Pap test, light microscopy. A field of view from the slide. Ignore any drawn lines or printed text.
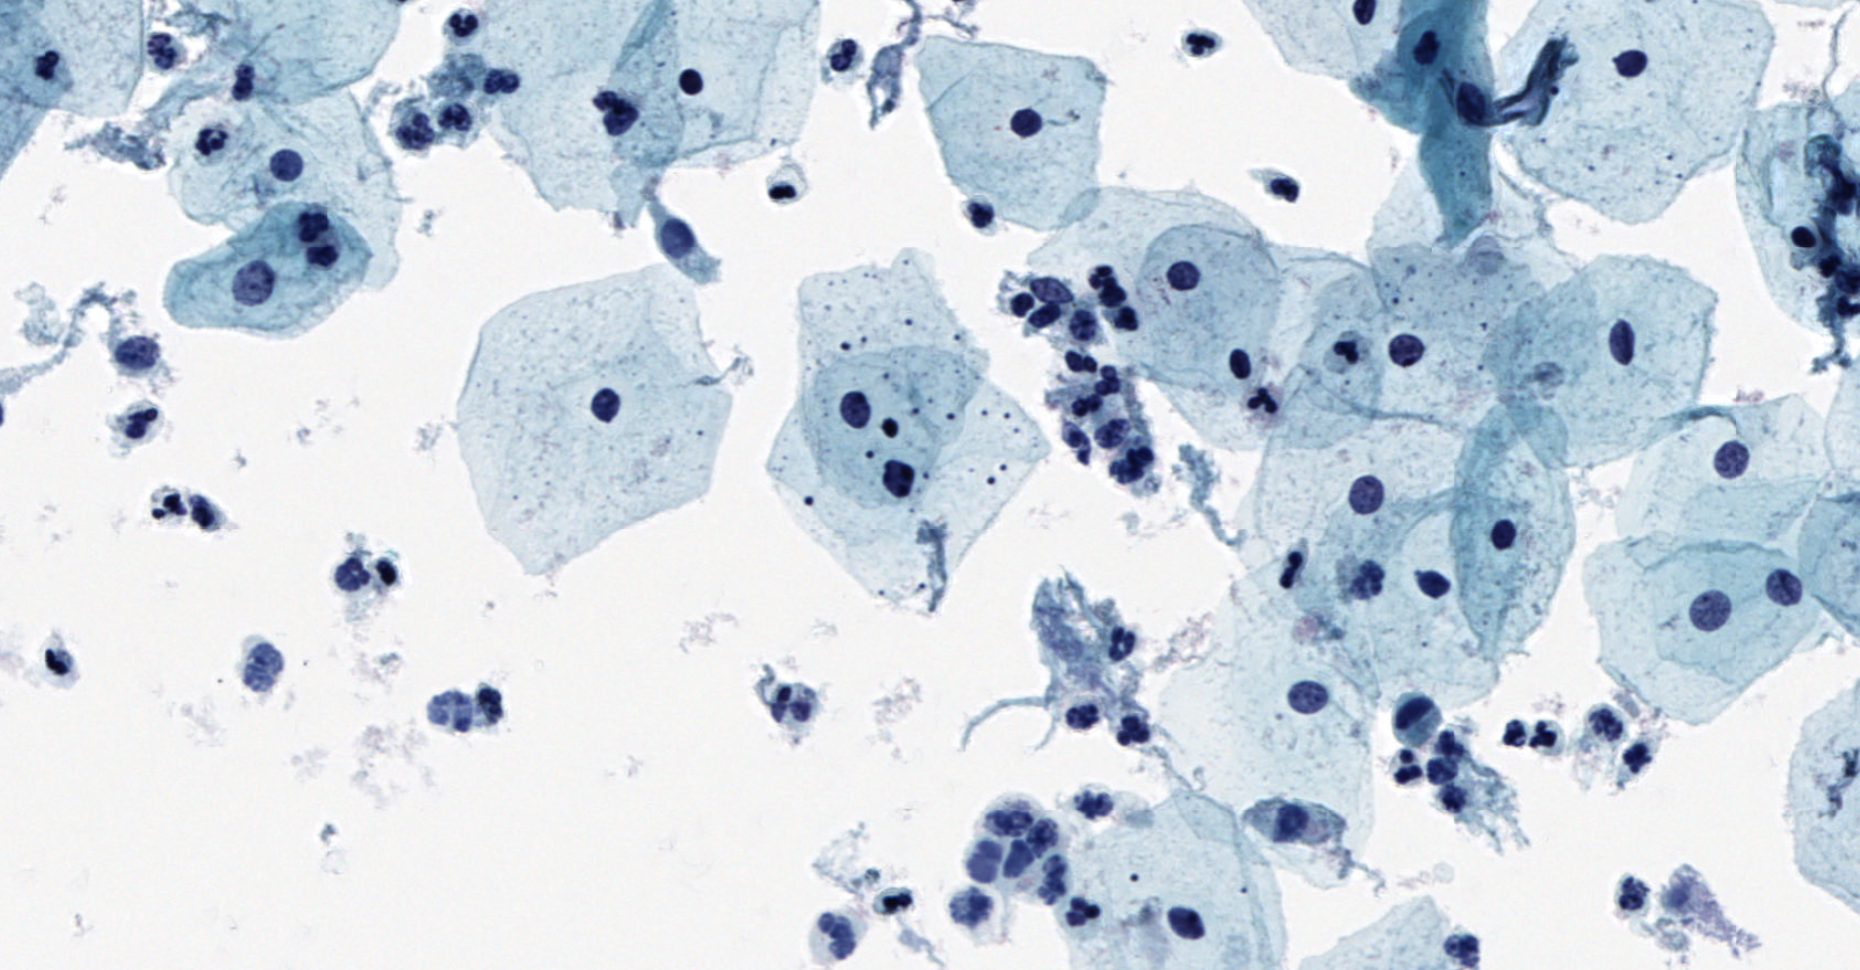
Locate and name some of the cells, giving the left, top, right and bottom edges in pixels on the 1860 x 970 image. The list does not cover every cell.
Intermediate squamous cell(s) at left=22, top=12, right=424, bottom=381
Polymorphonuclear neutrophil(s) at left=111, top=486, right=402, bottom=737
Polymorphonuclear neutrophil(s) at left=395, top=678, right=575, bottom=823
Superficial squamous cell(s) at left=422, top=276, right=750, bottom=600